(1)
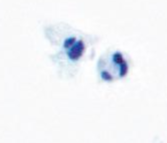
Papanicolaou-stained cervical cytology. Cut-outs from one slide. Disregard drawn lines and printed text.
Finding: neutrophil(s)
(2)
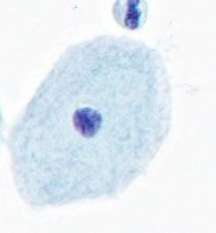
Finding: intermediate squamous cell(s)
Category: normal cellular component
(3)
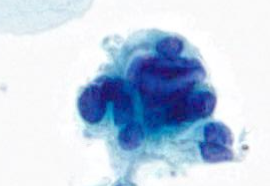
Finding: atypical endocervical cells, not otherwise specified
Category: epithelial cell abnormality, glandular